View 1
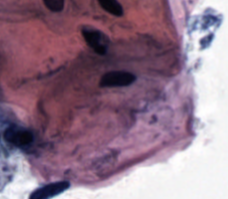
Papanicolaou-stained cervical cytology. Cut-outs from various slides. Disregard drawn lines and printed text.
Finding: superficial squamous cell(s)
Category: normal cellular component
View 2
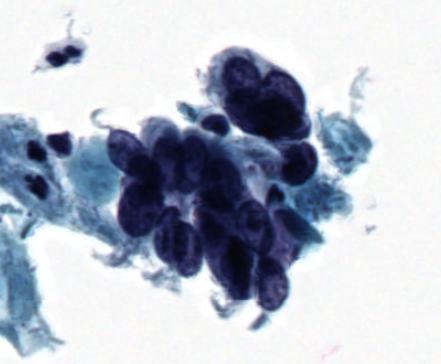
Finding: adenocarcinoma, not otherwise specified
Category: epithelial cell abnormality, glandular